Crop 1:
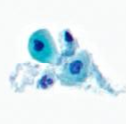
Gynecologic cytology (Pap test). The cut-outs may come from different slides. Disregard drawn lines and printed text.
Seen here: squamous metaplasia (category: non-neoplastic finding).
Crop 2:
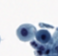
Squamous metaplasia. Category: non-neoplastic finding.
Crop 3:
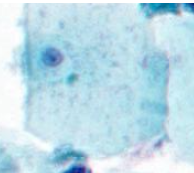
Seen here: superficial squamous cell(s) (category: normal cellular component).
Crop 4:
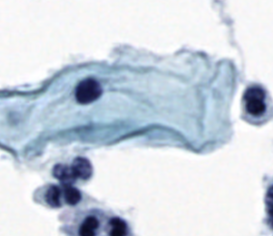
The finding here is intermediate squamous cell(s).
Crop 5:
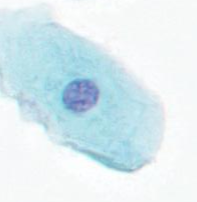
Seen here: intermediate squamous cell(s) (category: normal cellular component).
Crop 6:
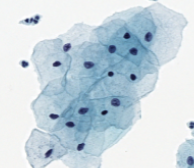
Seen here: intermediate squamous cell(s) (category: normal cellular component).
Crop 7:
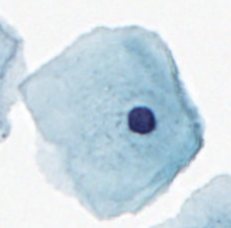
The finding here is intermediate squamous cell(s).
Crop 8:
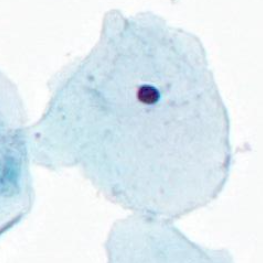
This shows superficial squamous cell(s).